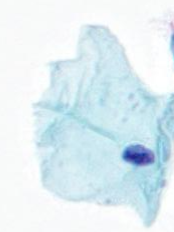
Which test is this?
Cervical cytology, Papanicolaou stain.
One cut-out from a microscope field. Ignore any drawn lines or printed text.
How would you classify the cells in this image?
Intermediate squamous cell(s). Category: normal cellular component.